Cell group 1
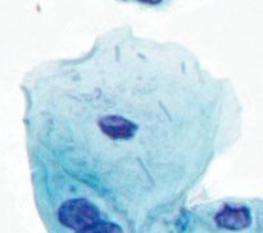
Papanicolaou-stained cervical cytology.
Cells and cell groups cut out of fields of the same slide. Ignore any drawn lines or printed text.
{"finding": "superficial squamous cell(s)", "category": "normal cellular component"}
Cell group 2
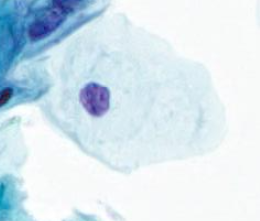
{"finding": "superficial squamous cell(s)", "category": "normal cellular component"}
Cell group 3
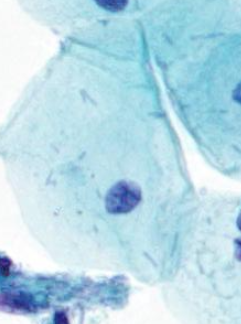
{"finding": "superficial squamous cell(s)", "category": "normal cellular component"}
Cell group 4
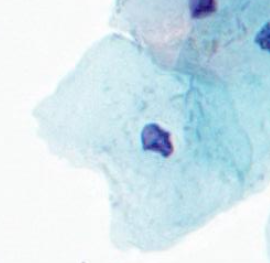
{"finding": "superficial squamous cell(s)", "category": "normal cellular component"}
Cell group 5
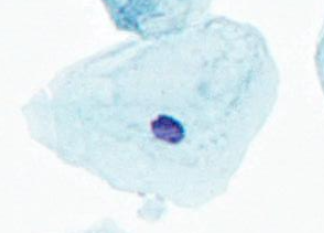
{"finding": "superficial squamous cell(s)", "category": "normal cellular component"}
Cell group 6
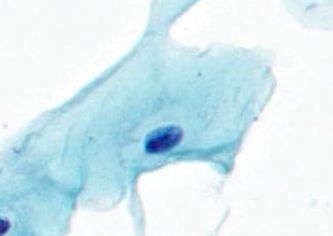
{"finding": "superficial squamous cell(s)", "category": "normal cellular component"}